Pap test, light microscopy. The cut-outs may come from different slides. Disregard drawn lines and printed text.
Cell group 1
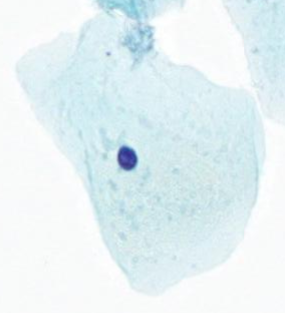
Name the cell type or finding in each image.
This shows intermediate squamous cell(s).
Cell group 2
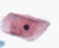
Seen here: superficial squamous cell(s) (category: normal cellular component).
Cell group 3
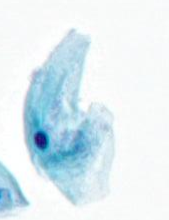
Superficial squamous cell(s). Category: normal cellular component.
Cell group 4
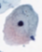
Read as superficial squamous cell(s).
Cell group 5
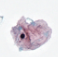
This shows superficial squamous cell(s).
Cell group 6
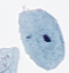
Intermediate squamous cell(s). Category: normal cellular component.